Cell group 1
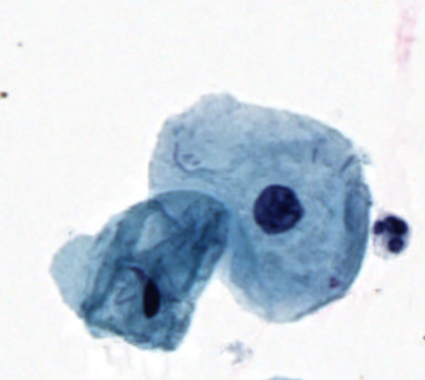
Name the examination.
Pap test, light microscopy.
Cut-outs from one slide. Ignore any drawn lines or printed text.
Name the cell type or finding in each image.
This shows intermediate squamous cell(s).
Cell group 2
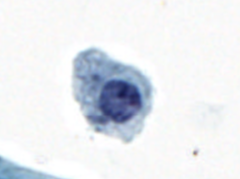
Squamous metaplasia. Category: non-neoplastic finding.
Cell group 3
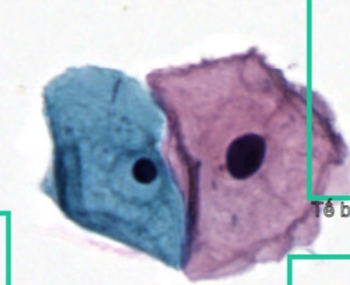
Interpretation: superficial squamous cell(s).
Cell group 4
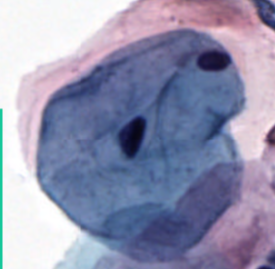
Seen here: superficial squamous cell(s) (category: normal cellular component).
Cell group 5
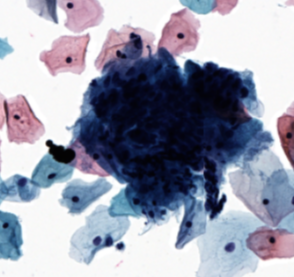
Read as endocervical glandular cell(s).
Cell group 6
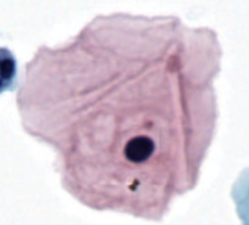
Seen here: superficial squamous cell(s) (category: normal cellular component).
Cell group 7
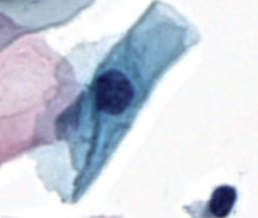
This shows intermediate squamous cell(s).
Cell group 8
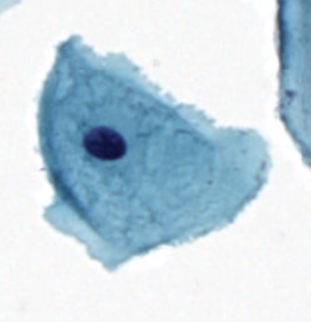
Intermediate squamous cell(s).